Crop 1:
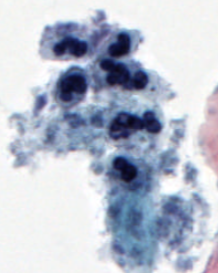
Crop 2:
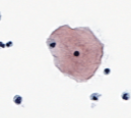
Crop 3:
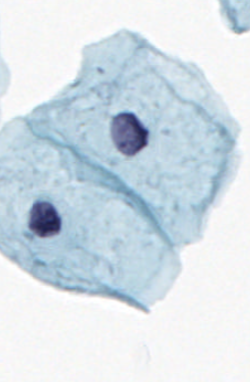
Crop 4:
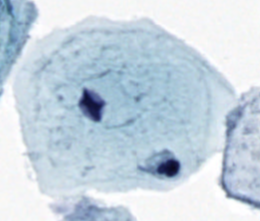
Gynecologic cytology (Pap test).
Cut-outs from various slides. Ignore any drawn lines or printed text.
Crop 1: polymorphonuclear neutrophil(s)
Crop 2: superficial squamous cell(s)
Crop 3: intermediate squamous cell(s)
Crop 4: superficial squamous cell(s)